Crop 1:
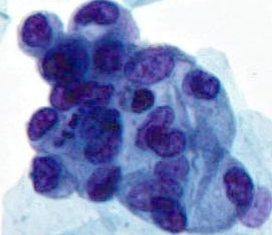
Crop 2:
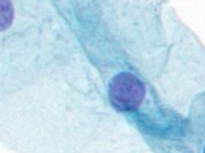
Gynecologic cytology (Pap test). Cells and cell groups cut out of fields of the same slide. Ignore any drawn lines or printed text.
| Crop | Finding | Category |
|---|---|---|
| 1 | atypical squamous cells, cannot exclude HSIL (ASC-H) | epithelial cell abnormality, squamous |
| 2 | intermediate squamous cell(s) | normal cellular component |